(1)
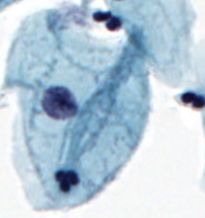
Pap test, light microscopy.
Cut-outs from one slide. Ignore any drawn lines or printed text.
The finding here is intermediate squamous cell(s).
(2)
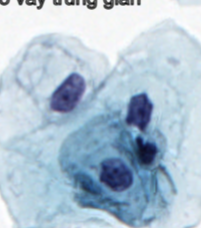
This shows intermediate squamous cell(s).
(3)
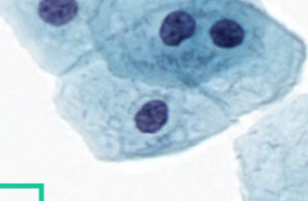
The finding here is intermediate squamous cell(s).